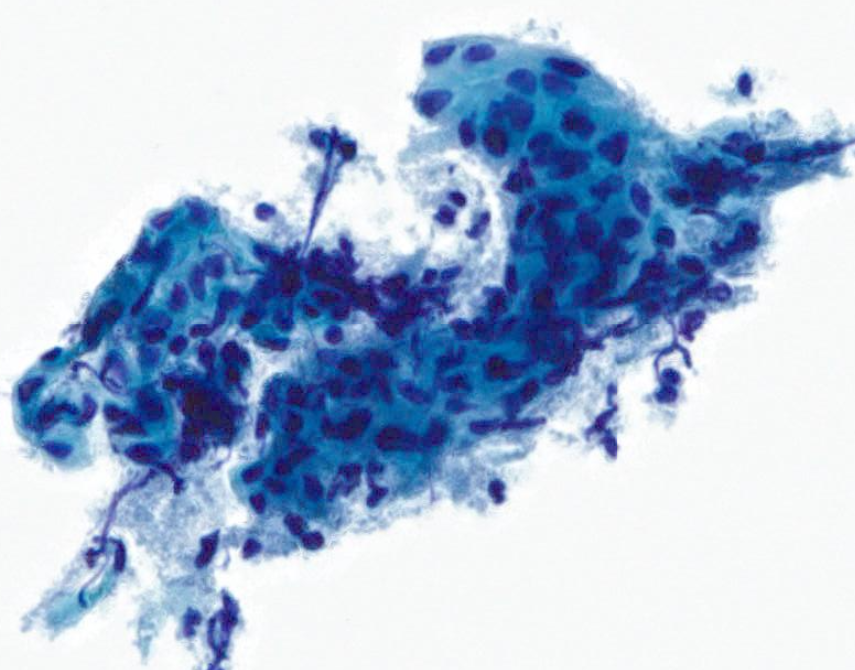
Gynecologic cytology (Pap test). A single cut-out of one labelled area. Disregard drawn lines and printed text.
Finding: parabasal cell(s)
Category: normal cellular component